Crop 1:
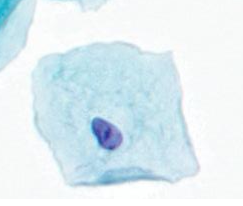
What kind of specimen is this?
Pap test, light microscopy.
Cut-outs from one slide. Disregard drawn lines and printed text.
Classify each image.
Intermediate squamous cell(s). Category: normal cellular component.
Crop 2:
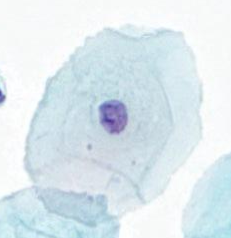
Read as intermediate squamous cell(s).
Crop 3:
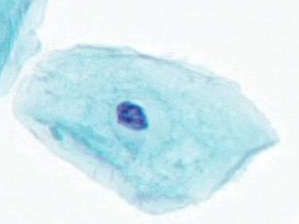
Seen here: intermediate squamous cell(s) (category: normal cellular component).
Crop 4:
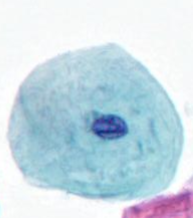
Intermediate squamous cell(s).
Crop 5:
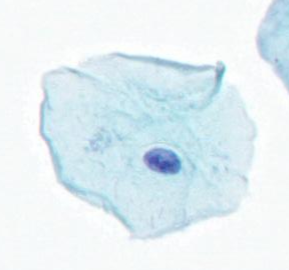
Intermediate squamous cell(s).
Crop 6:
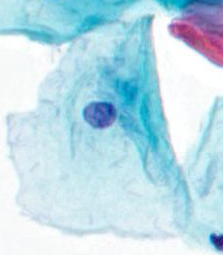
Intermediate squamous cell(s).
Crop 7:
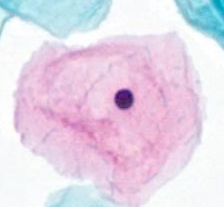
Seen here: superficial squamous cell(s) (category: normal cellular component).
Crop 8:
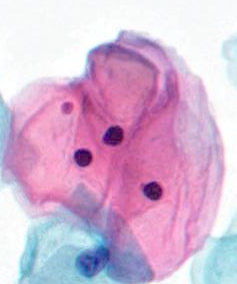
Superficial squamous cell(s).